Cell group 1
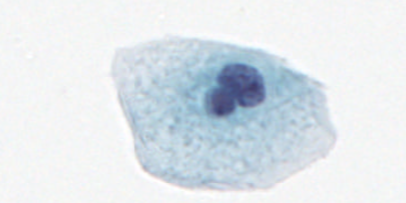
Cervical cytology, Papanicolaou stain.
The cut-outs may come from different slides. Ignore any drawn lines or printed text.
Intermediate squamous cell(s).
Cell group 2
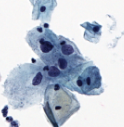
This shows LSIL.
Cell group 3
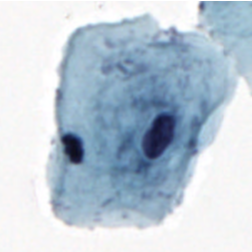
The finding here is superficial squamous cell(s).